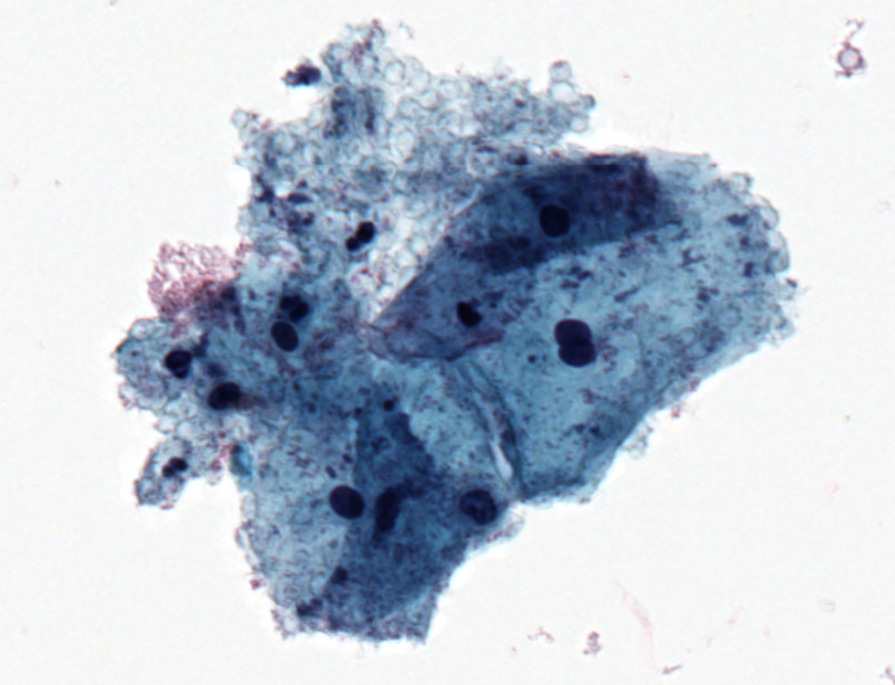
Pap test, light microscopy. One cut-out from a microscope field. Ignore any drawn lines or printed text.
Gardnerella vaginalis (shift in flora suggestive of bacterial vaginosis).